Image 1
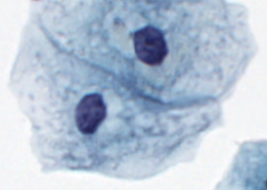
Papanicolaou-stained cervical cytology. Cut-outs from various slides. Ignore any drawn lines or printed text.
Finding: intermediate squamous cell(s)
Category: normal cellular component
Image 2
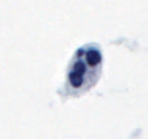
Finding: polymorphonuclear neutrophil(s)
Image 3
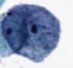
Finding: Gardnerella vaginalis (shift in flora suggestive of bacterial vaginosis)
Category: organism
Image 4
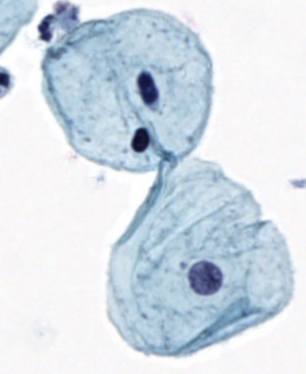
Finding: intermediate squamous cell(s)
Category: normal cellular component
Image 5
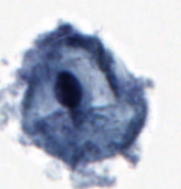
Finding: Gardnerella vaginalis (shift in flora suggestive of bacterial vaginosis)
Category: organism